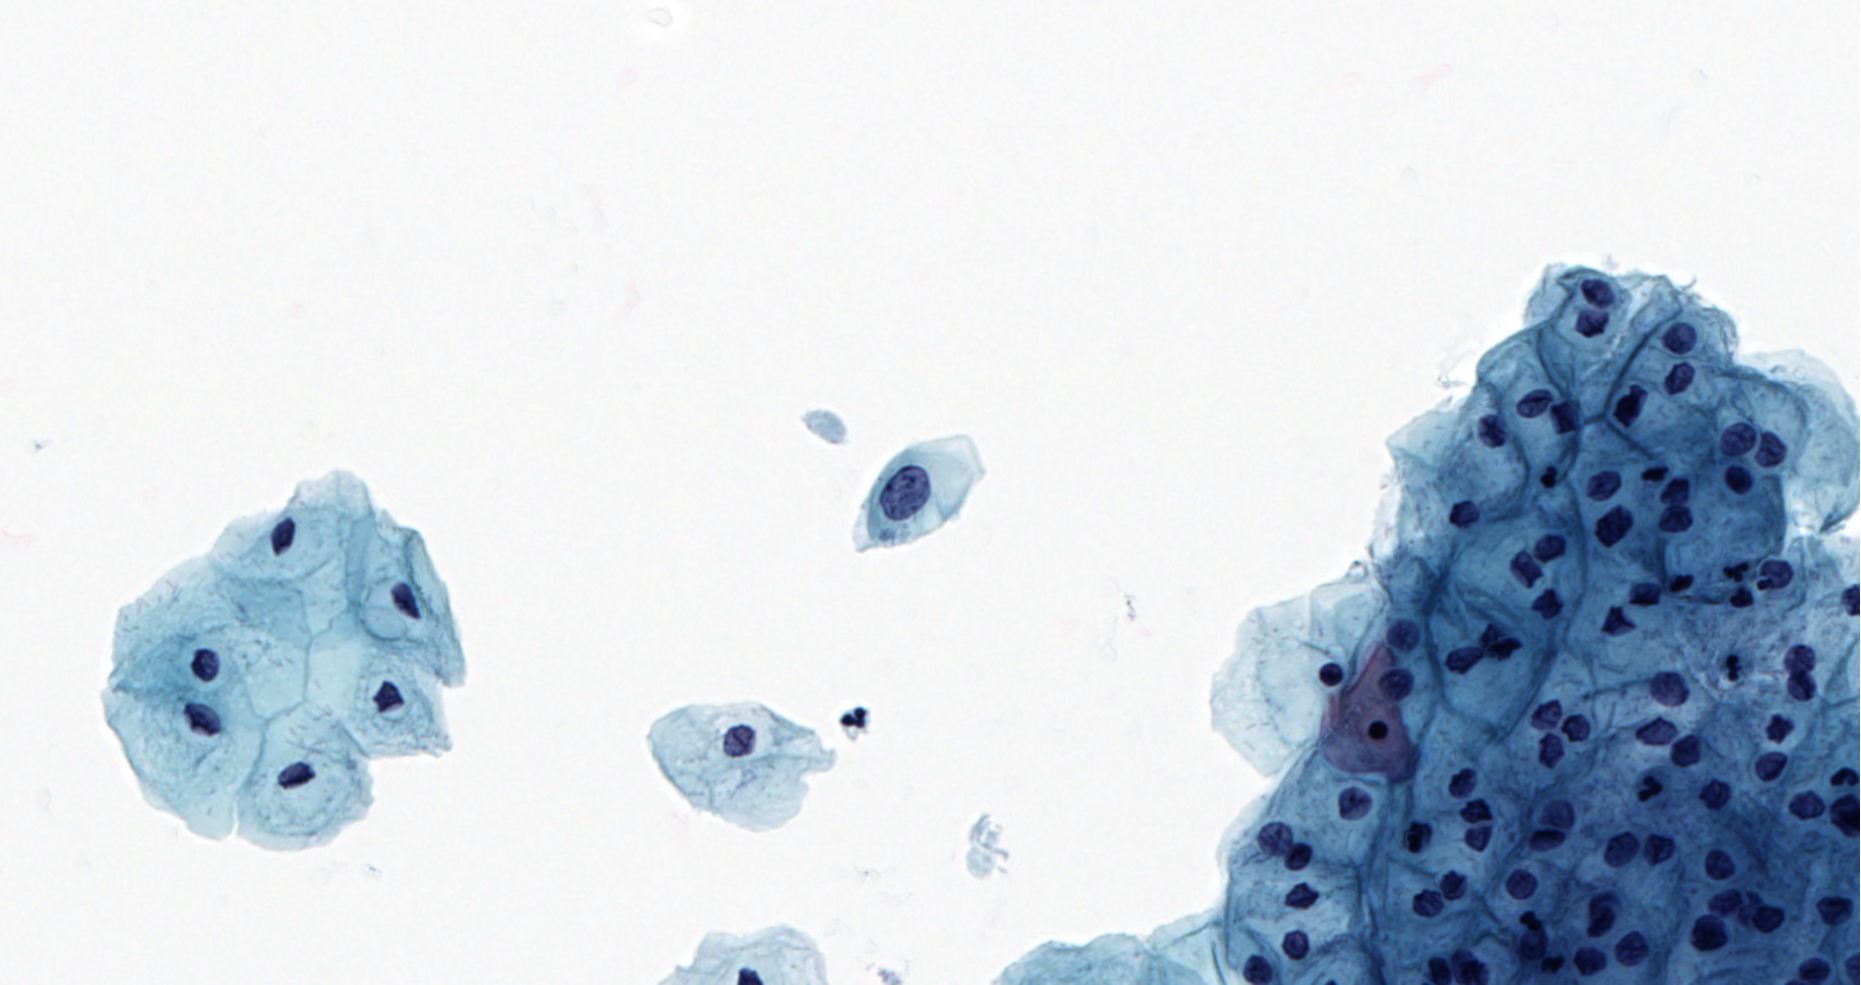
Pap test, light microscopy.
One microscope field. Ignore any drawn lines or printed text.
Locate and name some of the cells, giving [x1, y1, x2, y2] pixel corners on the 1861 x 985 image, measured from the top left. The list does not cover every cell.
Intermediate squamous cell(s) at [63, 467, 501, 872]
Intermediate squamous cell(s) at [634, 666, 824, 841]
Polymorphonuclear neutrophil(s) at [820, 695, 888, 749]
Atypical squamous cells of undetermined significance (ASC-US) at [835, 419, 1111, 592]
Intermediate squamous cell(s) at [1242, 207, 1861, 975]